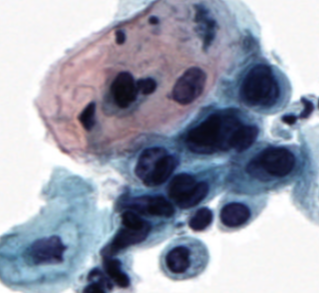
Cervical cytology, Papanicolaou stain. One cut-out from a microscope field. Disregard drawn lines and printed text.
{"finding": "HSIL", "category": "epithelial cell abnormality, squamous"}